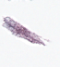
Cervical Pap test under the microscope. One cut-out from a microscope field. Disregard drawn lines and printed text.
Read as keratotic change.